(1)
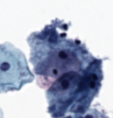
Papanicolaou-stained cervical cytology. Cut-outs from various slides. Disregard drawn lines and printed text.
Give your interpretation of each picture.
Gardnerella vaginalis (shift in flora suggestive of bacterial vaginosis).
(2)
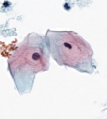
Keratotic change.
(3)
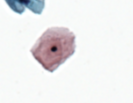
Superficial squamous cell(s).
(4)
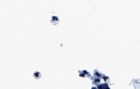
Interpretation: neutrophil(s).
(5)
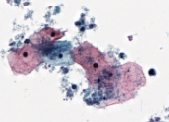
Superficial squamous cell(s). Category: normal cellular component.
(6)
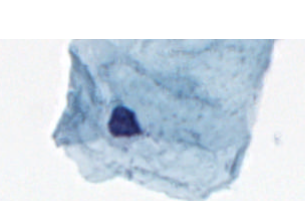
Intermediate squamous cell(s).